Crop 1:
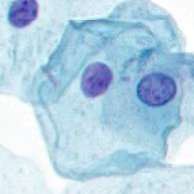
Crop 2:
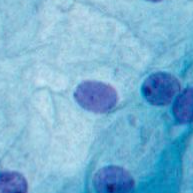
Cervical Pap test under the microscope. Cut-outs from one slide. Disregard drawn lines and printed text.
Crop 1: intermediate squamous cell(s)
Crop 2: intermediate squamous cell(s)